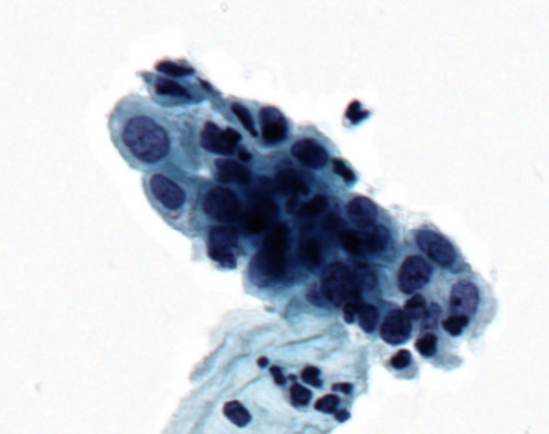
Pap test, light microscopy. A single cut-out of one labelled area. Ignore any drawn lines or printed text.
Finding: HSIL
Category: epithelial cell abnormality, squamous